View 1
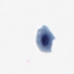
Gynecologic cytology (Pap test).
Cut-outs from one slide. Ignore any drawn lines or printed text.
Interpretation: squamous metaplasia.
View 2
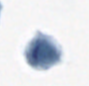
Trichomonas vaginalis. Category: organism.
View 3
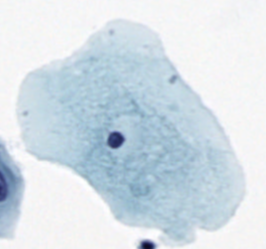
The finding here is superficial squamous cell(s).
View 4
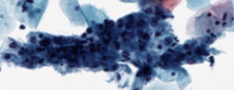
Interpretation: squamous cell(s) with repair.
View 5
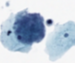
Interpretation: shift in flora suggestive of bacterial vaginosis.
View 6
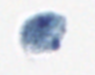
The finding here is Trichomonas vaginalis.
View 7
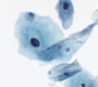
Seen here: intermediate squamous cell(s) (category: normal cellular component).
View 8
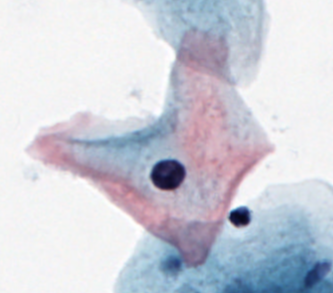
Seen here: intermediate squamous cell(s) (category: normal cellular component).